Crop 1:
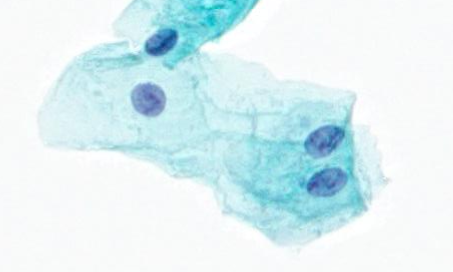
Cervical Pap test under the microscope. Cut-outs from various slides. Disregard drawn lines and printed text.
The finding here is intermediate squamous cell(s).
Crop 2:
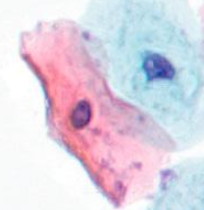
The finding here is superficial squamous cell(s).
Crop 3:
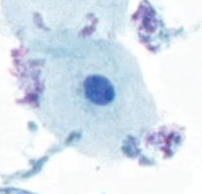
Interpretation: intermediate squamous cell(s).
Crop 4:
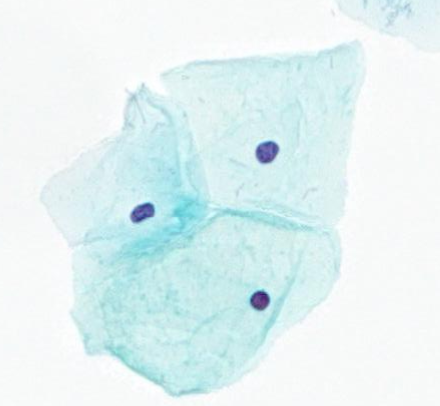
Read as superficial squamous cell(s).